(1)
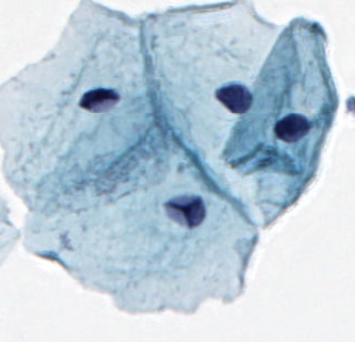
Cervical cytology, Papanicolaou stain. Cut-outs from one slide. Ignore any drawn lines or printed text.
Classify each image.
Intermediate squamous cell(s). Category: normal cellular component.
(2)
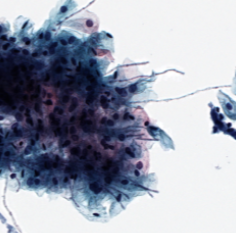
The finding here is Candida spp.
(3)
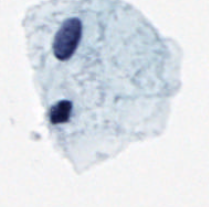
This shows intermediate squamous cell(s).
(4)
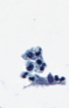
This shows neutrophil(s).
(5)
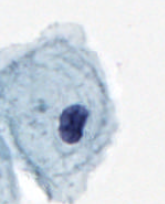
This shows intermediate squamous cell(s).
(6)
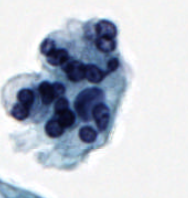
This shows neutrophil(s).